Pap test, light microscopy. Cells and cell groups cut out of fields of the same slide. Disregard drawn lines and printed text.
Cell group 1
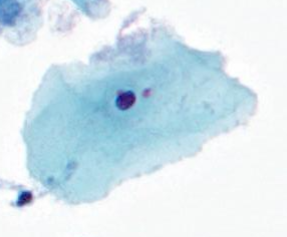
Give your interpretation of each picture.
Superficial squamous cell(s). Category: normal cellular component.
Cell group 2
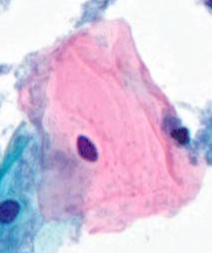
This shows superficial squamous cell(s).